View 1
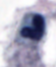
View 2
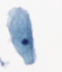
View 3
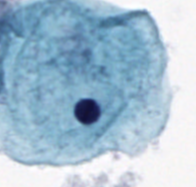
Cervical cytology, Papanicolaou stain.
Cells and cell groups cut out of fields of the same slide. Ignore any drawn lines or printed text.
View 1: neutrophil(s)
View 2: superficial squamous cell(s)
View 3: superficial squamous cell(s)